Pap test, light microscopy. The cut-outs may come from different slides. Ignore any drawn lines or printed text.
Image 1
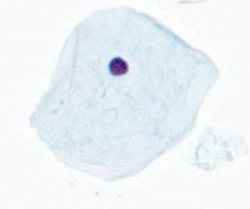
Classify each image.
Seen here: superficial squamous cell(s) (category: normal cellular component).
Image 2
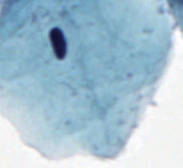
The finding here is superficial squamous cell(s).
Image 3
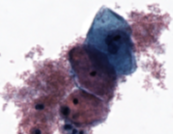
Read as shift in flora suggestive of bacterial vaginosis.
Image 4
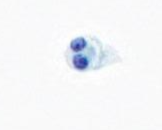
The finding here is neutrophil(s).